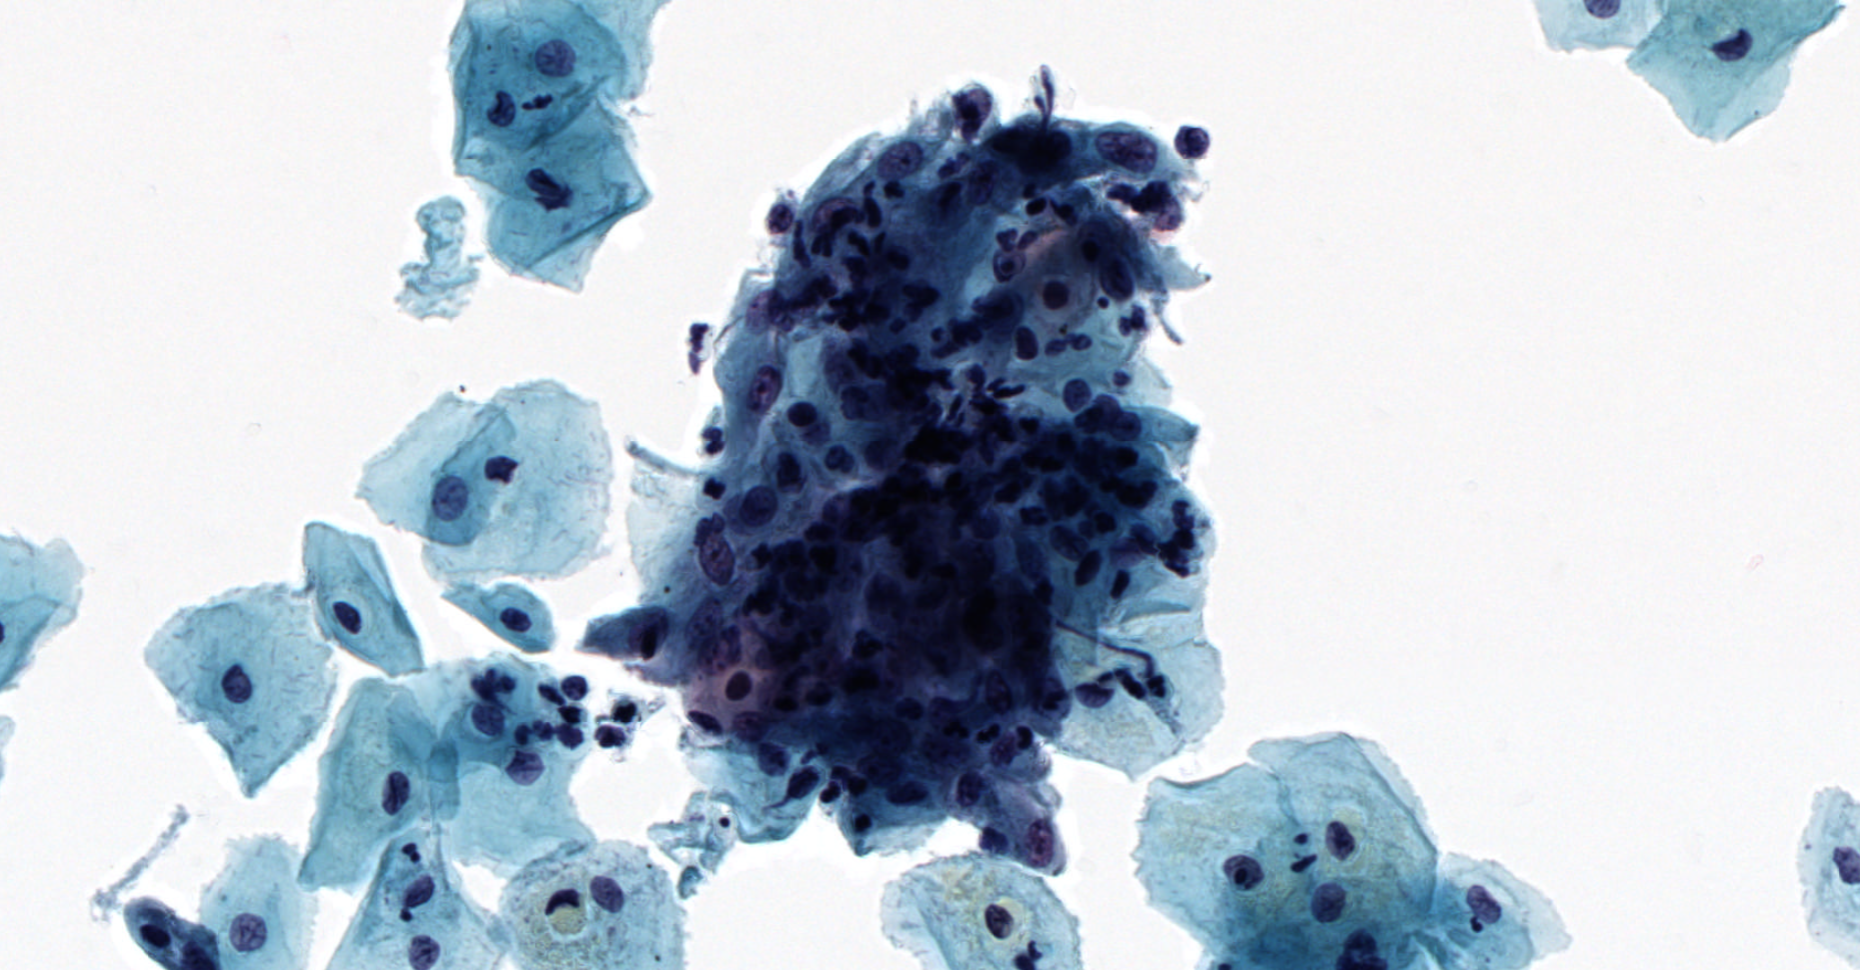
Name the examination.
Papanicolaou-stained cervical cytology.
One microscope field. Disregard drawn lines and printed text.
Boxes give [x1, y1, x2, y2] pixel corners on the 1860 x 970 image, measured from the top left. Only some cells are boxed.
Intermediate squamous cell(s) at [85, 569, 341, 794]
Intermediate squamous cell(s) at [334, 353, 516, 578]
Intermediate squamous cell(s) at [350, 0, 645, 276]
High-grade squamous intraepithelial lesion (HSIL) at [636, 36, 1340, 901]
Intermediate squamous cell(s) at [1482, 0, 1860, 193]